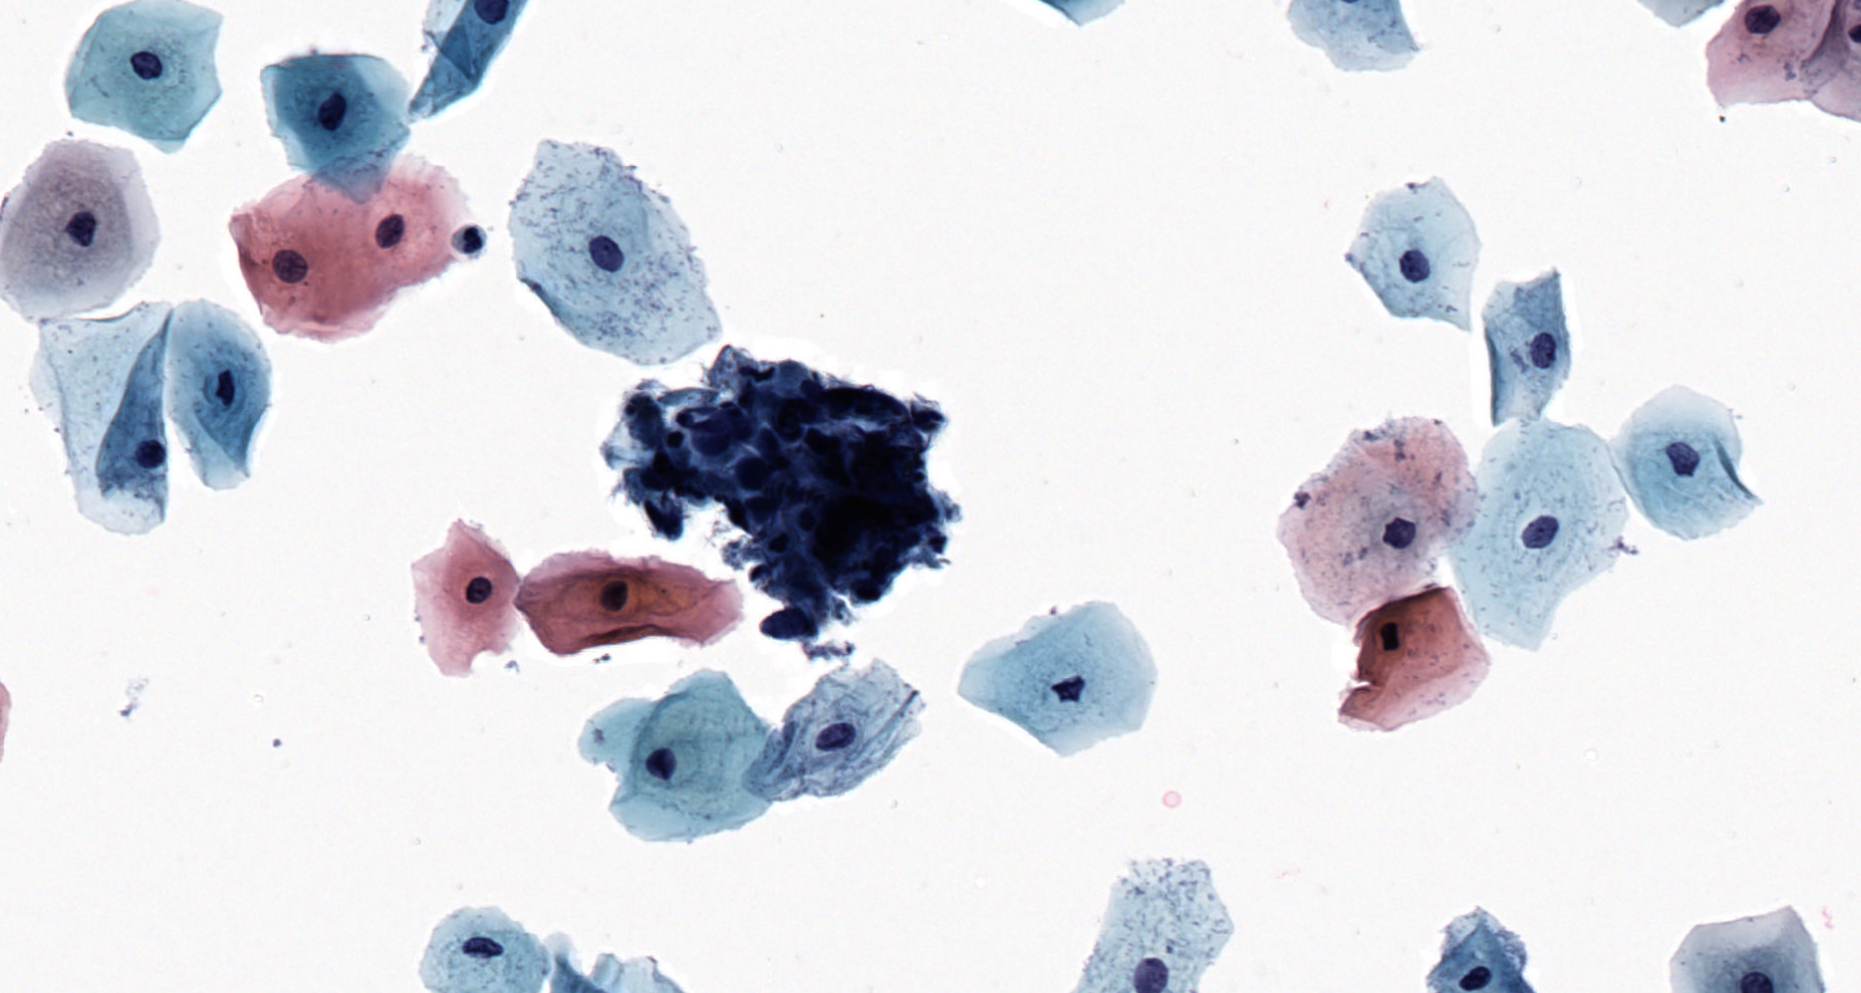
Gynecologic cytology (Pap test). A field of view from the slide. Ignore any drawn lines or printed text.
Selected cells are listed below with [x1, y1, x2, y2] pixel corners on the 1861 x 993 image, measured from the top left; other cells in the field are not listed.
ASC-US at [379, 495, 756, 675]
Endocervical cell(s) at [609, 347, 997, 648]
Superficial squamous cell(s) at [1296, 567, 1526, 791]